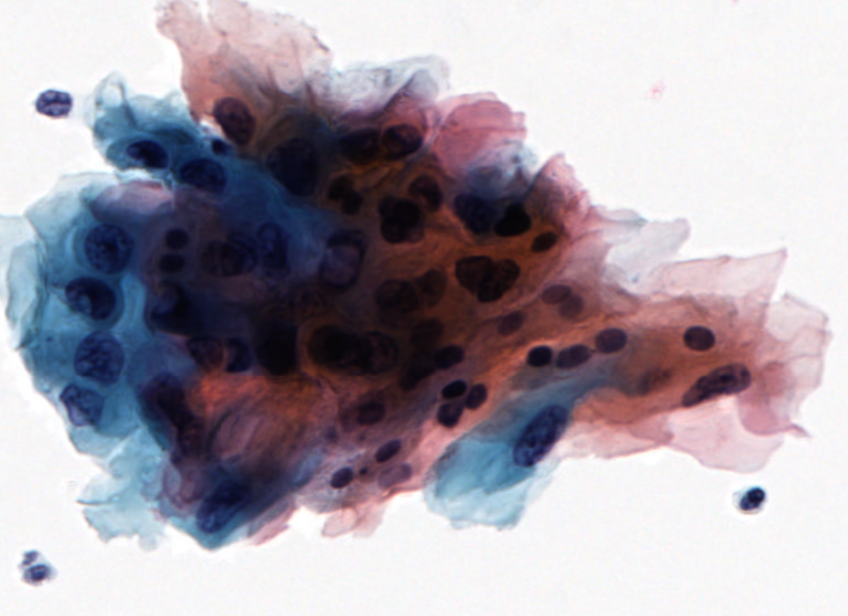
Cervical cytology, Papanicolaou stain.
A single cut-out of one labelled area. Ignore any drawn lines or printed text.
Finding: low-grade squamous intraepithelial lesion (LSIL)
Category: epithelial cell abnormality, squamous